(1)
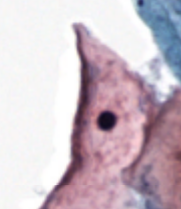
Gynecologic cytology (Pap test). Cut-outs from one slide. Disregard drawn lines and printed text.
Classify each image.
Superficial squamous cell(s).
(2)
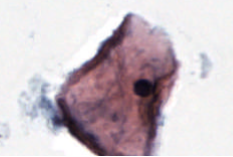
Seen here: superficial squamous cell(s) (category: normal cellular component).
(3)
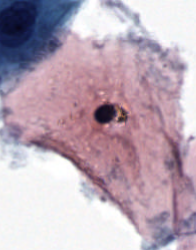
Superficial squamous cell(s). Category: normal cellular component.
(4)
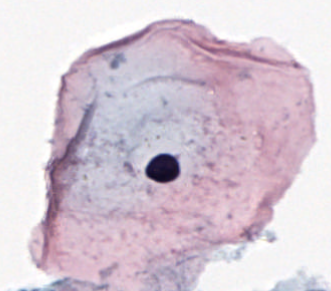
The finding here is superficial squamous cell(s).
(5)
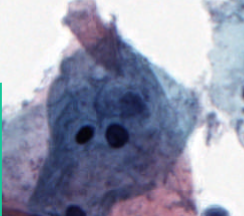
Seen here: intermediate squamous cell(s) (category: normal cellular component).